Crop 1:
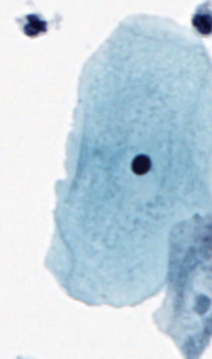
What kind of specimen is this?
Papanicolaou-stained cervical cytology.
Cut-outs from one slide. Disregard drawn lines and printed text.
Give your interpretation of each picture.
The finding here is superficial squamous cell(s).
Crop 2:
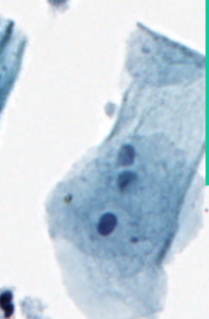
This shows intermediate squamous cell(s).
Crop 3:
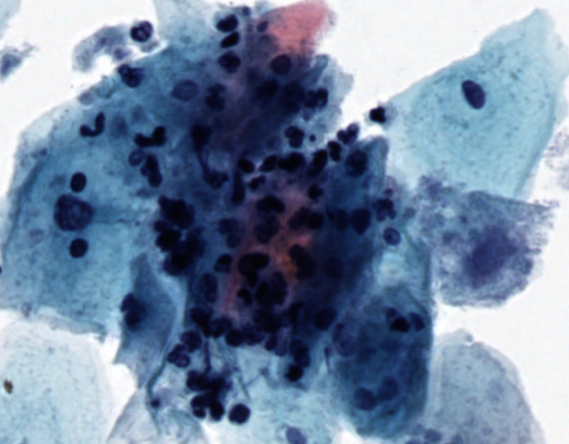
Seen here: shift in flora suggestive of bacterial vaginosis (category: organism).